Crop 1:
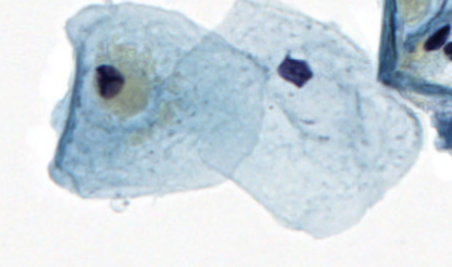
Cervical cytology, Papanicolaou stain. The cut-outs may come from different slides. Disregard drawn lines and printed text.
Intermediate squamous cell(s).
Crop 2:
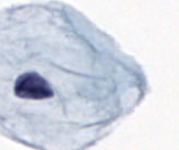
Intermediate squamous cell(s). Category: normal cellular component.
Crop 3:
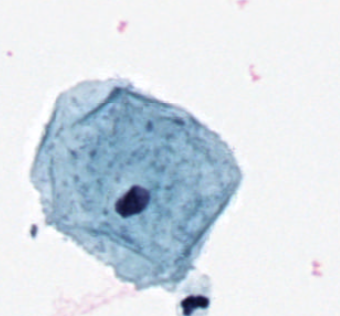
Intermediate squamous cell(s).
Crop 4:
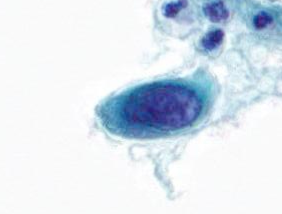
The finding here is HSIL.
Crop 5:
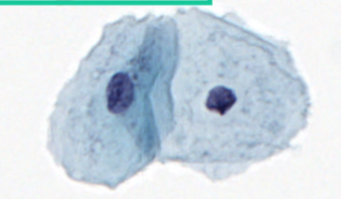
Intermediate squamous cell(s).
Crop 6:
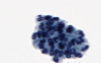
Read as polymorphonuclear neutrophil(s).